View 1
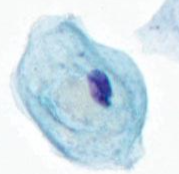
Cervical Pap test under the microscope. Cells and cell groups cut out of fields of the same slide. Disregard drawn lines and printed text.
Interpretation: intermediate squamous cell(s).
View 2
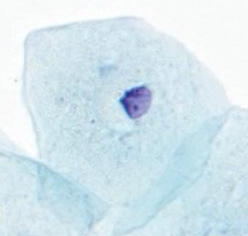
Intermediate squamous cell(s). Category: normal cellular component.
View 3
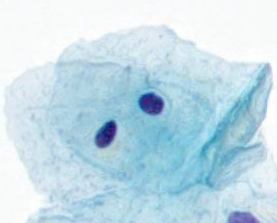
Interpretation: superficial squamous cell(s).